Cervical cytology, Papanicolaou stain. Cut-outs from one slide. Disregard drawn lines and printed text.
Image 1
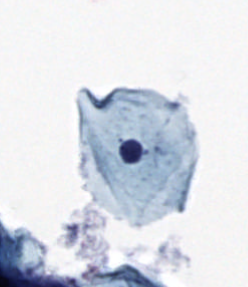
{"finding": "intermediate squamous cell(s)", "category": "normal cellular component"}
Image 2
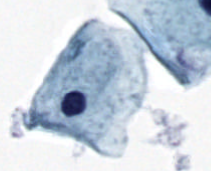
{"finding": "intermediate squamous cell(s)", "category": "normal cellular component"}